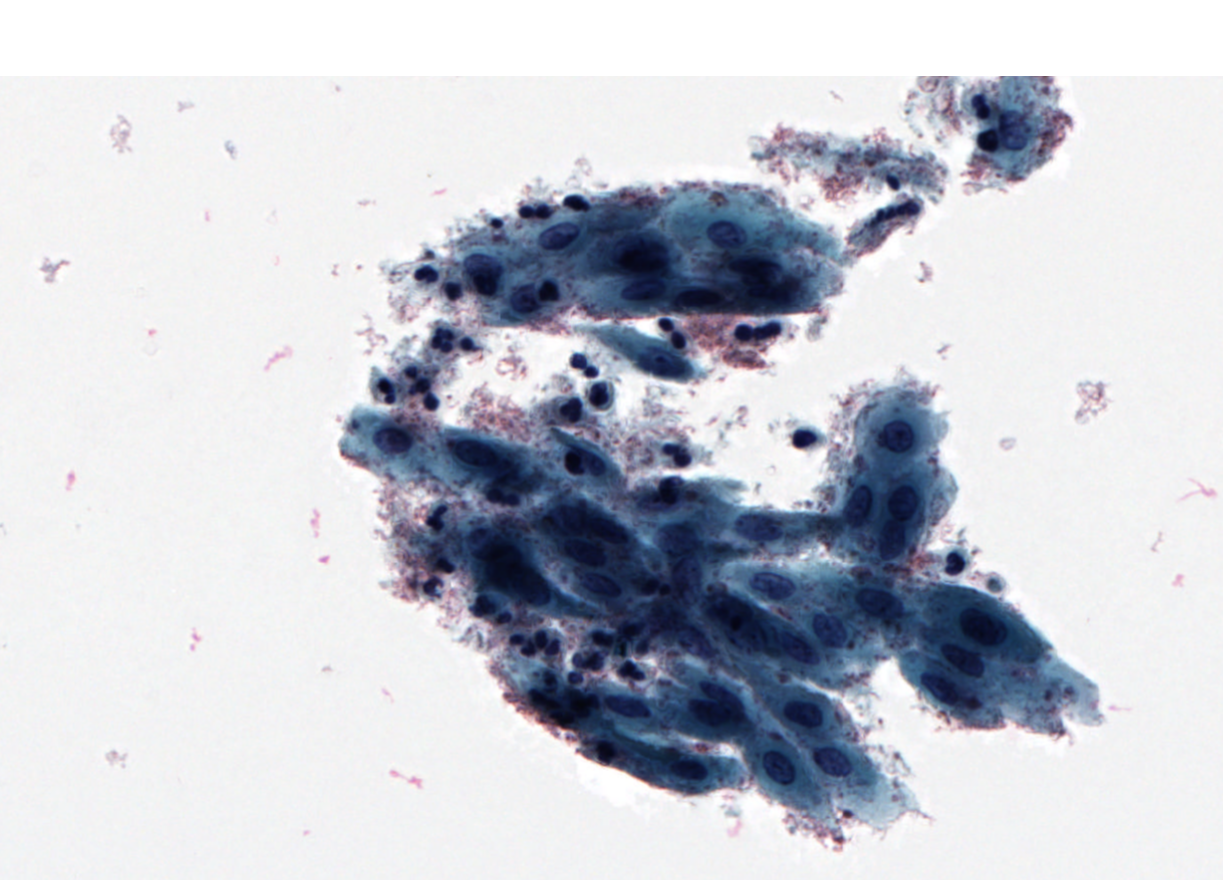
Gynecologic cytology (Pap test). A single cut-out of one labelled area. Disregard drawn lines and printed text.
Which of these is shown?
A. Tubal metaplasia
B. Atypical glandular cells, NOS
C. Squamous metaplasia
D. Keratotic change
C. Squamous metaplasia